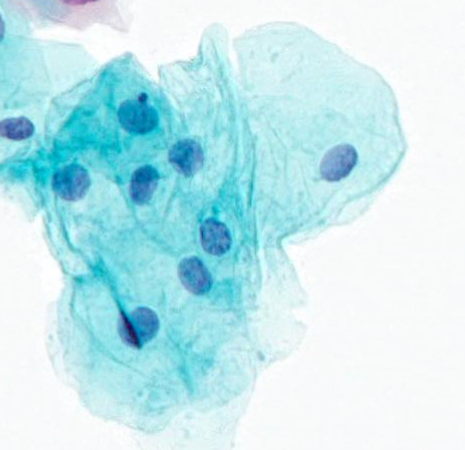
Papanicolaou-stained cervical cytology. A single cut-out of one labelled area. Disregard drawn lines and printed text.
Finding: intermediate squamous cell(s)
Category: normal cellular component